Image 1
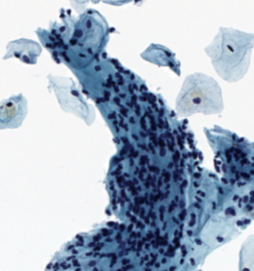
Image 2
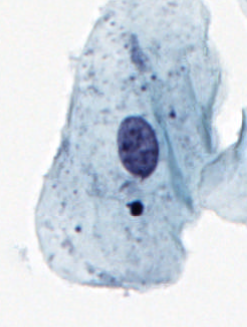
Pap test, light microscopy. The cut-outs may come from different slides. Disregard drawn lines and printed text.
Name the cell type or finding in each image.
Image 1: polymorphonuclear neutrophil(s)
Image 2: ASC-US